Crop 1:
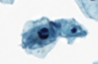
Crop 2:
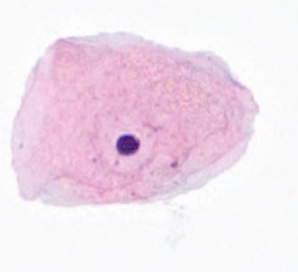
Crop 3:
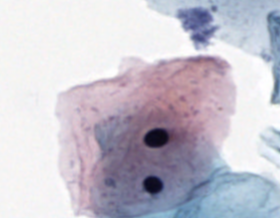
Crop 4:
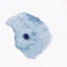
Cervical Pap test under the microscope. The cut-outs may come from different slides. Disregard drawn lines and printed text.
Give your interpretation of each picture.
Crop 1: atypical squamous cells of undetermined significance (ASC-US)
Crop 2: superficial squamous cell(s)
Crop 3: superficial squamous cell(s)
Crop 4: superficial squamous cell(s)